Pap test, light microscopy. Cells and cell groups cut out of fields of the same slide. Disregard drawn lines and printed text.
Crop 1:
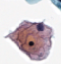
{"finding": "superficial squamous cell(s)", "category": "normal cellular component"}
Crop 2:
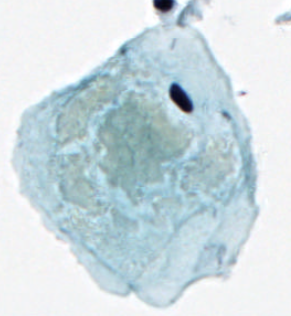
{"finding": "intermediate squamous cell(s)", "category": "normal cellular component"}
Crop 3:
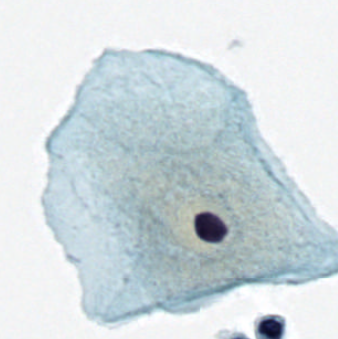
{"finding": "intermediate squamous cell(s)", "category": "normal cellular component"}
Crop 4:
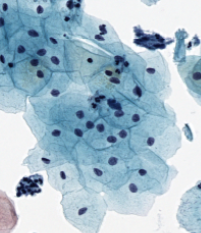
{"finding": "intermediate squamous cell(s)", "category": "normal cellular component"}
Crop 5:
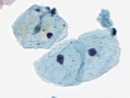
{"finding": "intermediate squamous cell(s)", "category": "normal cellular component"}